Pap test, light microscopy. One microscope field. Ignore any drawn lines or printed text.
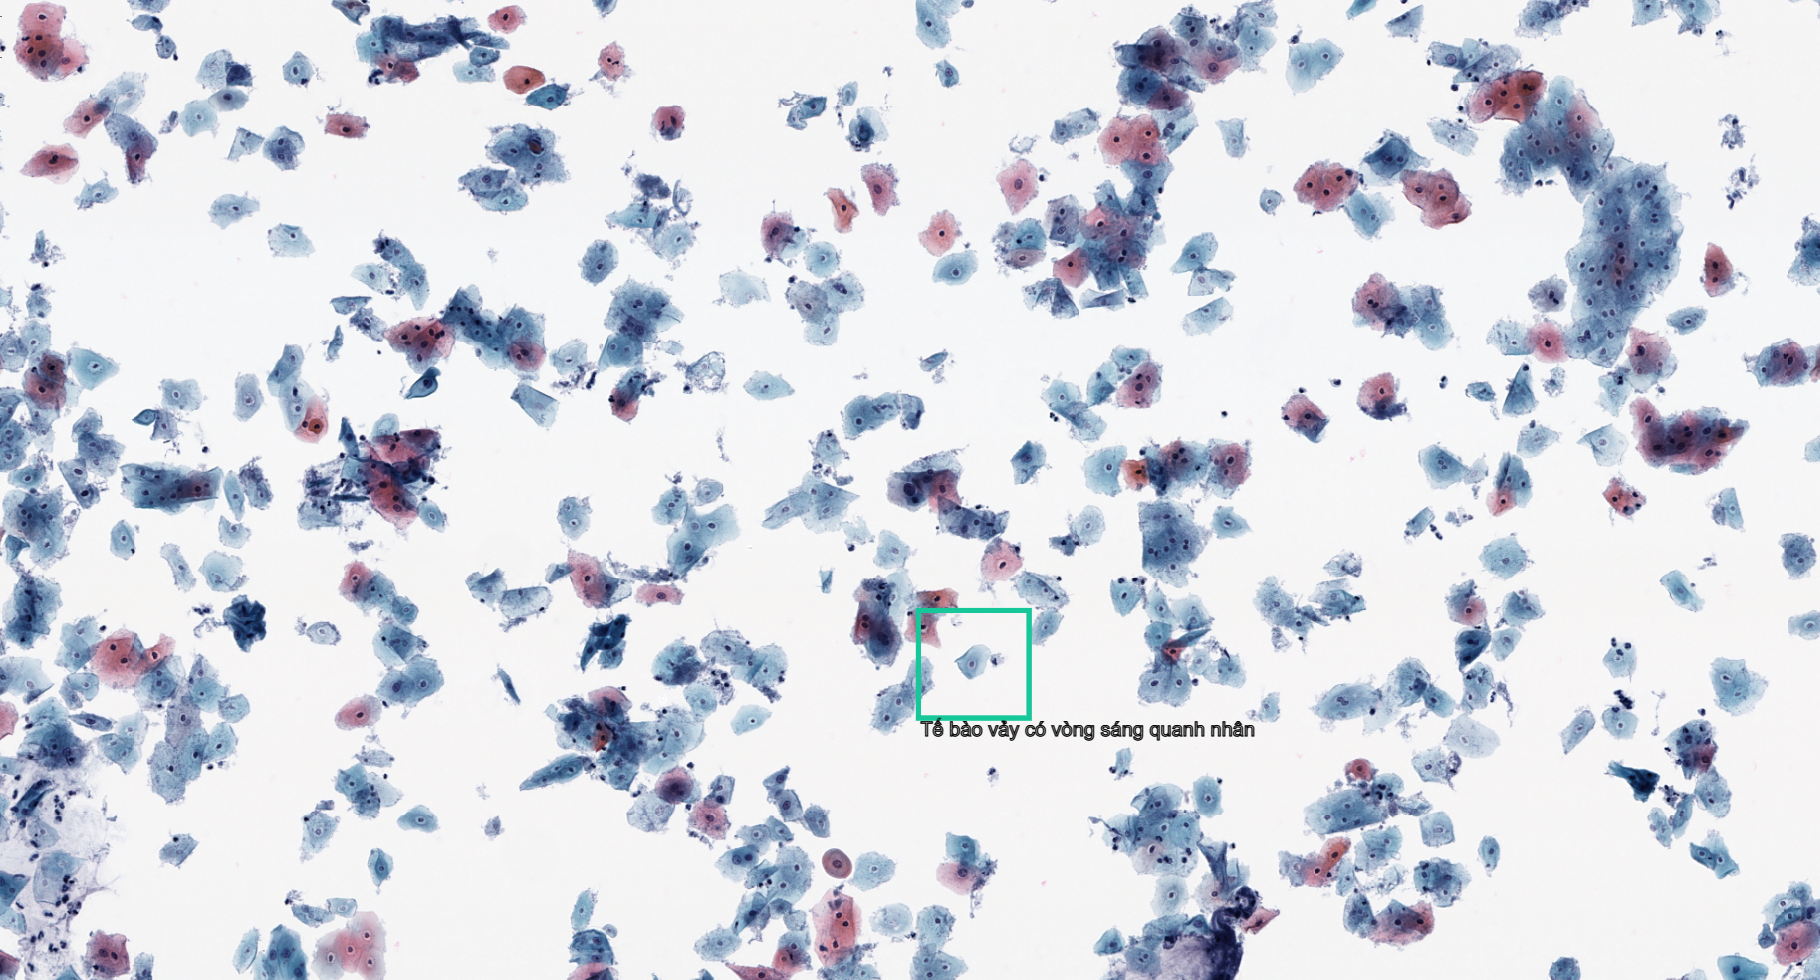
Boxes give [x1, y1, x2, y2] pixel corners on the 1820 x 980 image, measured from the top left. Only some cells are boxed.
1. Squamous cell(s) with a perinuclear halo: [112, 337, 250, 446]
2. Squamous cell(s) with a perinuclear halo: [350, 754, 489, 882]
3. Squamous cell(s) with a perinuclear halo: [908, 227, 1005, 314]
4. Squamous cell(s) with a perinuclear halo: [918, 610, 1029, 718]
5. Squamous cell(s) with a perinuclear halo: [1664, 446, 1804, 570]